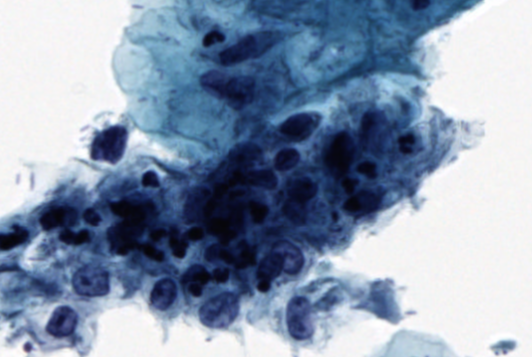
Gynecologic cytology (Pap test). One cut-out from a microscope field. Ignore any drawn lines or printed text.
Finding: tubal metaplasia
Category: non-neoplastic finding